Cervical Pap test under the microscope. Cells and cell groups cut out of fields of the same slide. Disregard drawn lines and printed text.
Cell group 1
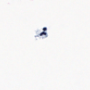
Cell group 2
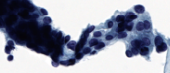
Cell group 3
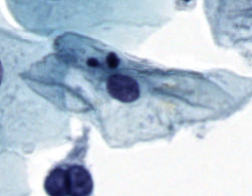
Cell group 1: polymorphonuclear neutrophil(s)
Cell group 2: ASC-H
Cell group 3: intermediate squamous cell(s)